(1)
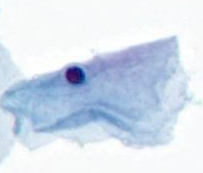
Papanicolaou-stained cervical cytology.
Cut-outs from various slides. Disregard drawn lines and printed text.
Interpretation: superficial squamous cell(s).
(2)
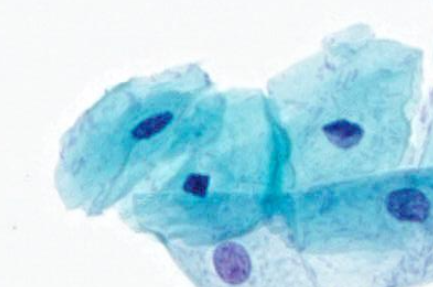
The finding here is superficial squamous cell(s).
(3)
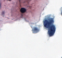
Interpretation: Trichomonas vaginalis.
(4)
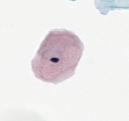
Superficial squamous cell(s).
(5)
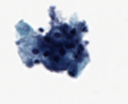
Read as shift in flora suggestive of bacterial vaginosis.